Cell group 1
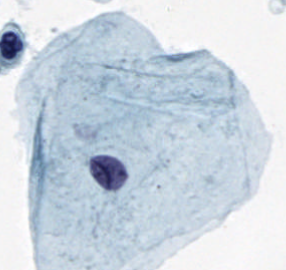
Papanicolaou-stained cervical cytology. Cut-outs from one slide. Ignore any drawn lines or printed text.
The finding here is intermediate squamous cell(s).
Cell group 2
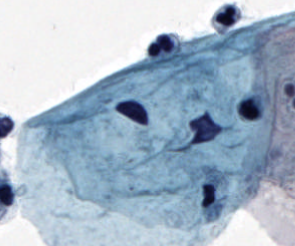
Seen here: superficial squamous cell(s) (category: normal cellular component).
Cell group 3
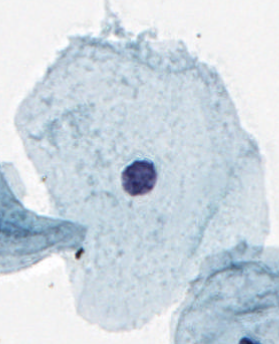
Interpretation: intermediate squamous cell(s).
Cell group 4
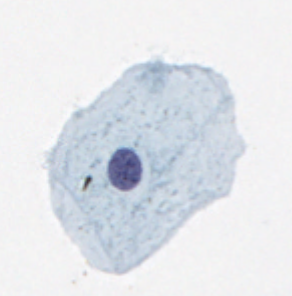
This shows intermediate squamous cell(s).
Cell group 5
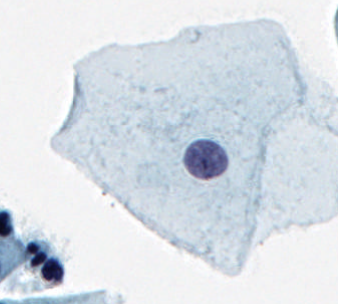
This shows intermediate squamous cell(s).
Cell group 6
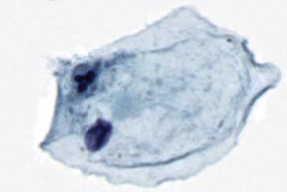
Interpretation: superficial squamous cell(s).